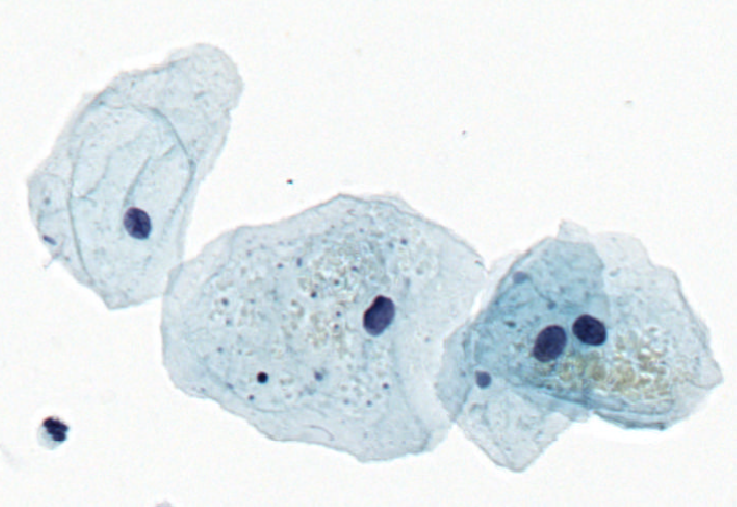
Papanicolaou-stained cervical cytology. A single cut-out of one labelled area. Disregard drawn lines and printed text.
Finding: intermediate squamous cell(s)
Category: normal cellular component